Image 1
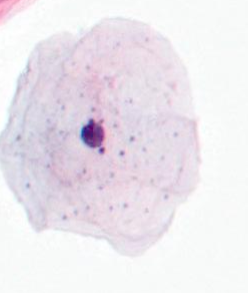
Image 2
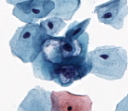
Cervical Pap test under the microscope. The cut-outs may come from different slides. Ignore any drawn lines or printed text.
Image 1: superficial squamous cell(s)
Image 2: low-grade squamous intraepithelial lesion (LSIL)